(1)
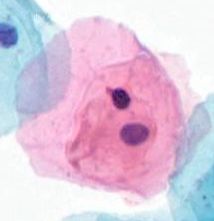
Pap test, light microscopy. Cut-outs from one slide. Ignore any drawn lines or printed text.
Seen here: superficial squamous cell(s) (category: normal cellular component).
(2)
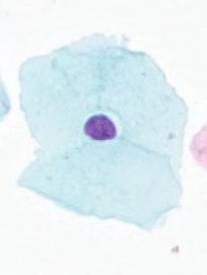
Intermediate squamous cell(s). Category: normal cellular component.
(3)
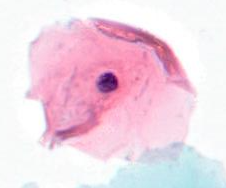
Superficial squamous cell(s).
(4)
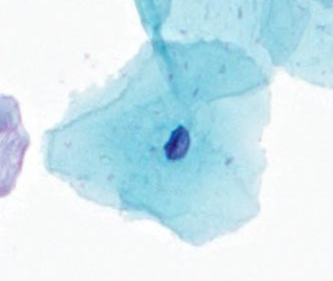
Seen here: intermediate squamous cell(s) (category: normal cellular component).
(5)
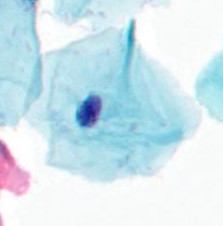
Intermediate squamous cell(s).
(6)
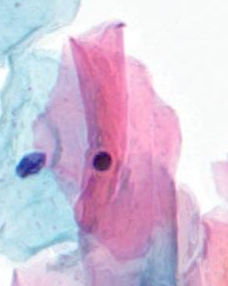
Interpretation: superficial squamous cell(s).